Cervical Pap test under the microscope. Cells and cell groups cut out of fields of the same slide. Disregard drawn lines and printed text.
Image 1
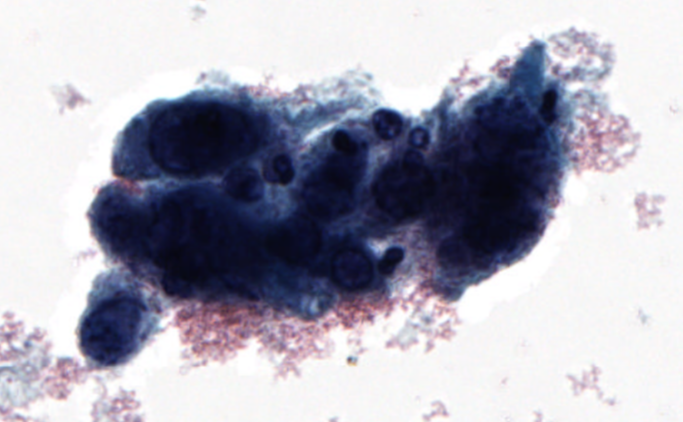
{"finding": "HSV-infected cell(s)", "category": "organism"}
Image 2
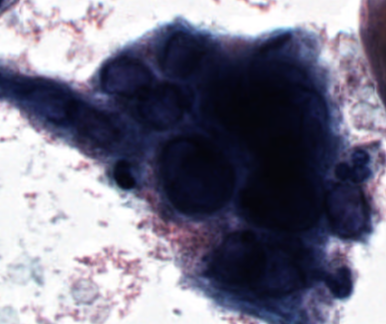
{"finding": "HSV-infected cell(s)", "category": "organism"}